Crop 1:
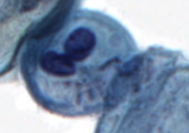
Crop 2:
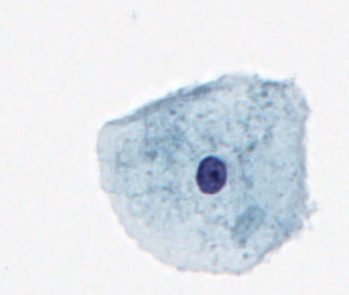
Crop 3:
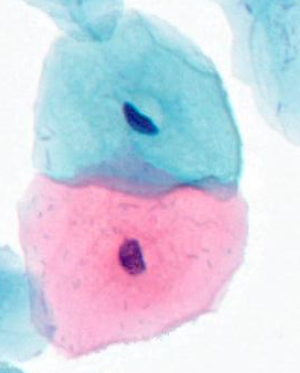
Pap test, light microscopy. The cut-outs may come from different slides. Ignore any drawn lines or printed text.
Crop 1: atypical squamous cells of undetermined significance (ASC-US)
Crop 2: intermediate squamous cell(s)
Crop 3: superficial squamous cell(s)